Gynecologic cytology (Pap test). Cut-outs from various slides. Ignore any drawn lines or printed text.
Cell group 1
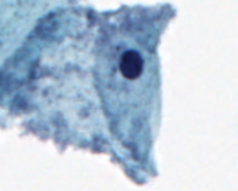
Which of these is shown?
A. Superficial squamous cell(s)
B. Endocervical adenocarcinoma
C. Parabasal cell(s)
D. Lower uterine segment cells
A. Superficial squamous cell(s)
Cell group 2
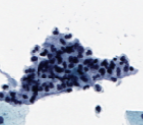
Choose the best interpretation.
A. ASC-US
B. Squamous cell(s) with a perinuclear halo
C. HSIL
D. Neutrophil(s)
D. Neutrophil(s)